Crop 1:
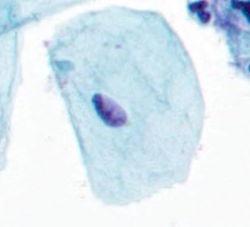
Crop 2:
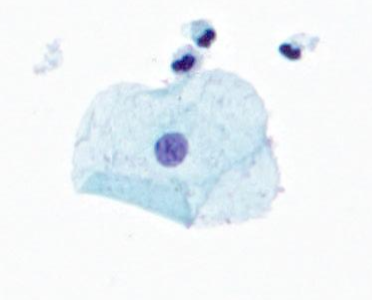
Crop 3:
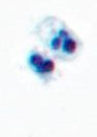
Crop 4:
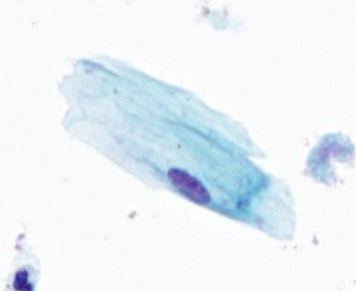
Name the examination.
Cervical cytology, Papanicolaou stain.
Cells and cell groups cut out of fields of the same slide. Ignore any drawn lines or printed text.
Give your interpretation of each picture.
Crop 1: intermediate squamous cell(s)
Crop 2: intermediate squamous cell(s)
Crop 3: polymorphonuclear neutrophil(s)
Crop 4: intermediate squamous cell(s)